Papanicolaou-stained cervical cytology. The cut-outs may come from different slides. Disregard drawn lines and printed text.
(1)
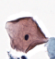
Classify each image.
Seen here: superficial squamous cell(s) (category: normal cellular component).
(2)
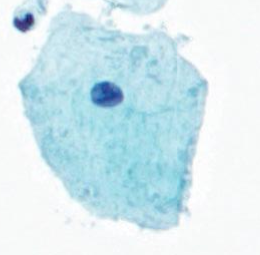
The finding here is intermediate squamous cell(s).